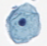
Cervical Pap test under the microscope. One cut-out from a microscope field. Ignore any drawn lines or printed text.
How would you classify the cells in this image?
The finding here is intermediate squamous cell(s).